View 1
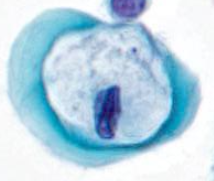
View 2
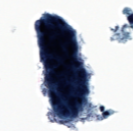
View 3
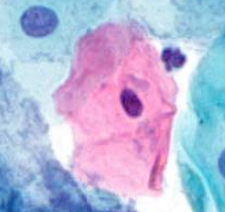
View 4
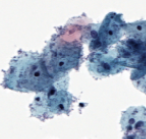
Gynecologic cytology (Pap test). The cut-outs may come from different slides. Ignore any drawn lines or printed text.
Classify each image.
View 1: LSIL
View 2: atypical glandular cells, favor neoplastic
View 3: superficial squamous cell(s)
View 4: Gardnerella vaginalis